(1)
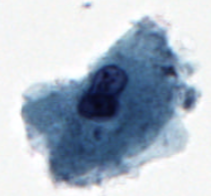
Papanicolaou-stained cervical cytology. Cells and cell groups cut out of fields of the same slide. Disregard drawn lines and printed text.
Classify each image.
This shows squamous cell(s) with repair.
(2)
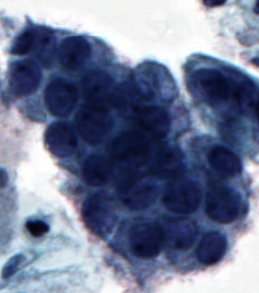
Seen here: endocervical cell(s) (category: normal cellular component).
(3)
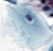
Interpretation: squamous cell(s) with a perinuclear halo.
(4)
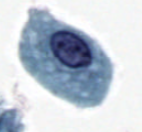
Squamous metaplasia.
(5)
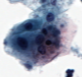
Squamous metaplasia.